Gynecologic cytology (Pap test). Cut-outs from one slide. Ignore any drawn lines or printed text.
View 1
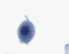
{"finding": "squamous metaplasia", "category": "non-neoplastic finding"}
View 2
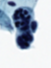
{"finding": "endocervical cell(s)", "category": "normal cellular component"}
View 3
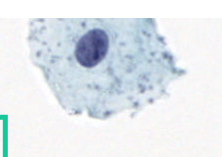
{"finding": "intermediate squamous cell(s)", "category": "normal cellular component"}
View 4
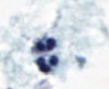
{"finding": "neutrophil(s)"}